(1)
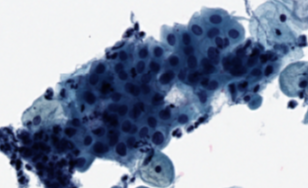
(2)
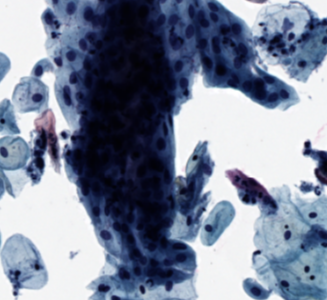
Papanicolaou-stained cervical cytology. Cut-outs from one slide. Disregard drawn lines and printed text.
{"image_1": "squamous metaplasia", "image_2": "intermediate squamous cell(s)"}